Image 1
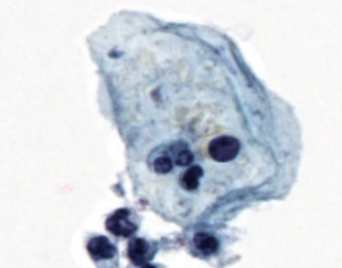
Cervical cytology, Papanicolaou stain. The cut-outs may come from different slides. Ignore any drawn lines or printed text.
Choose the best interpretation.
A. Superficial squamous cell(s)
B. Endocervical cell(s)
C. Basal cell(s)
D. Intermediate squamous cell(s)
D. Intermediate squamous cell(s)
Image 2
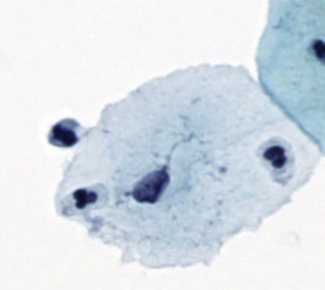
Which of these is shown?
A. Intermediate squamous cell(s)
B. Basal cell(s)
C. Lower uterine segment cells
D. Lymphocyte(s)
A. Intermediate squamous cell(s)
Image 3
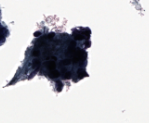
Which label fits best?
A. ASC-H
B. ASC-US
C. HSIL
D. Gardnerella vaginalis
C. HSIL